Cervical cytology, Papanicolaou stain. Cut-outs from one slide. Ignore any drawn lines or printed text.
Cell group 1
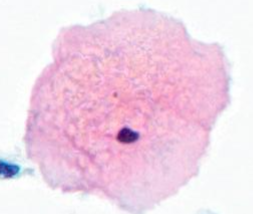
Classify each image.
The finding here is superficial squamous cell(s).
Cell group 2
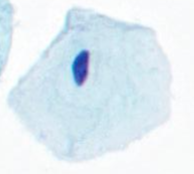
Interpretation: superficial squamous cell(s).
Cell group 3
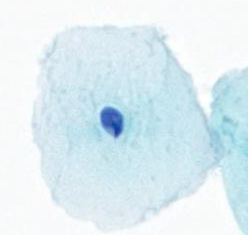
Read as superficial squamous cell(s).
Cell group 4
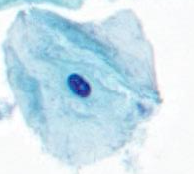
Superficial squamous cell(s).